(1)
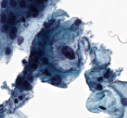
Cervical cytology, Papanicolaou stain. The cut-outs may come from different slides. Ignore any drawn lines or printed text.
The finding here is LSIL.
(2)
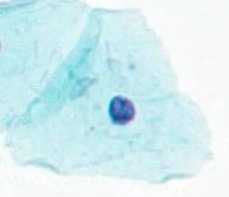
This shows superficial squamous cell(s).
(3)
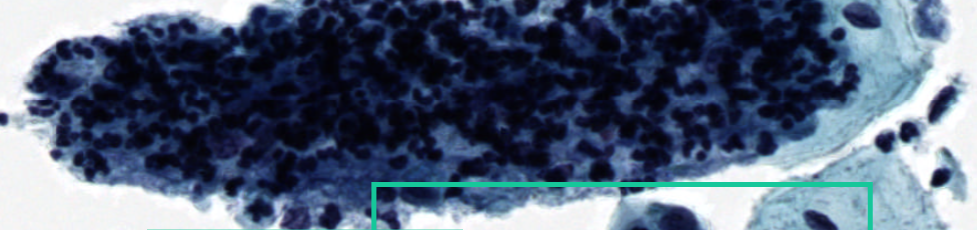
Interpretation: neutrophil(s).